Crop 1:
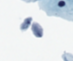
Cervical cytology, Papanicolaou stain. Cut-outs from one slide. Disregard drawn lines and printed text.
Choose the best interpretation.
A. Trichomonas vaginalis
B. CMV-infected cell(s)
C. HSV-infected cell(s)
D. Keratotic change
A. Trichomonas vaginalis
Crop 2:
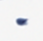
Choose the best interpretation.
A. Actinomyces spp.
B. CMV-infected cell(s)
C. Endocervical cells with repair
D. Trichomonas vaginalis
D. Trichomonas vaginalis
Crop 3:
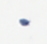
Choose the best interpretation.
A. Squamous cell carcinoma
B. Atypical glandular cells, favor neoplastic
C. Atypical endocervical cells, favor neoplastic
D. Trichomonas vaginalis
D. Trichomonas vaginalis